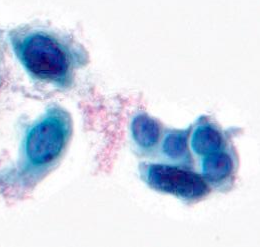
Gynecologic cytology (Pap test).
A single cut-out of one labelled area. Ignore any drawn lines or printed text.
Read as high-grade squamous intraepithelial lesion (HSIL).